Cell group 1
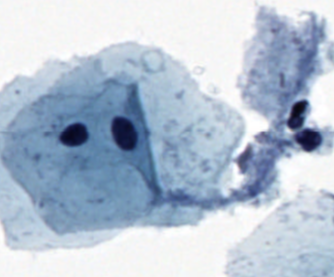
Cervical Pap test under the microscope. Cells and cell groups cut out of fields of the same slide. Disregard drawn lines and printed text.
Read as superficial squamous cell(s).
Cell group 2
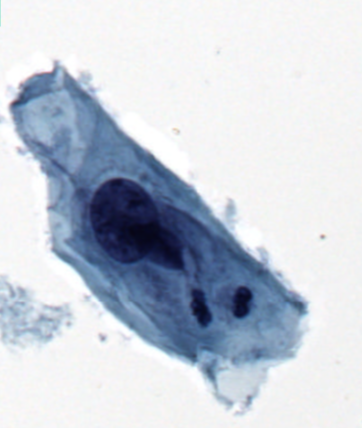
LSIL. Category: epithelial cell abnormality, squamous.
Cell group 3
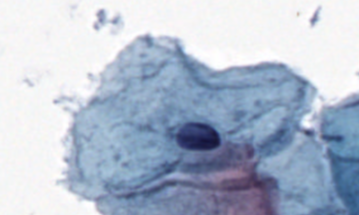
The finding here is intermediate squamous cell(s).